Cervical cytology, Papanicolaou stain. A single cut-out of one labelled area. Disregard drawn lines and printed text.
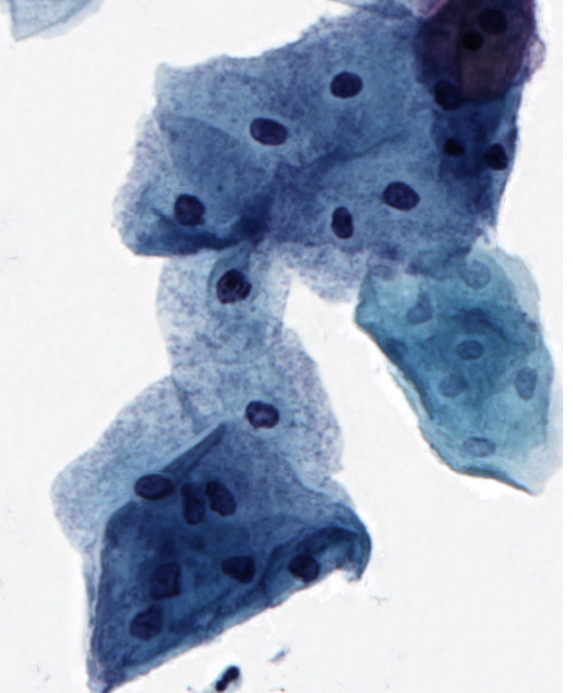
Intermediate squamous cell(s). Category: normal cellular component.